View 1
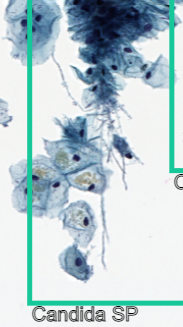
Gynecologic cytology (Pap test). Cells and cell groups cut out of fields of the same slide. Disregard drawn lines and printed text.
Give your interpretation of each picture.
Seen here: Candida spp. (category: organism).
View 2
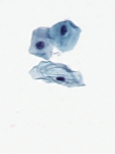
Seen here: intermediate squamous cell(s) (category: normal cellular component).
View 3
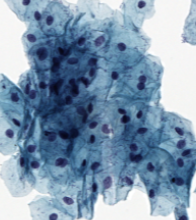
The finding here is intermediate squamous cell(s).
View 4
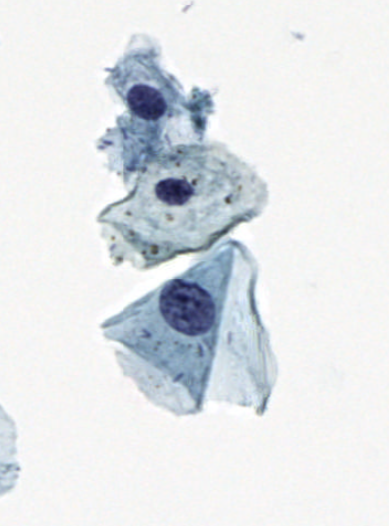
Read as intermediate squamous cell(s).
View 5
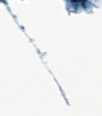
Interpretation: Candida spp.
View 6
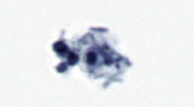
Read as neutrophil(s).
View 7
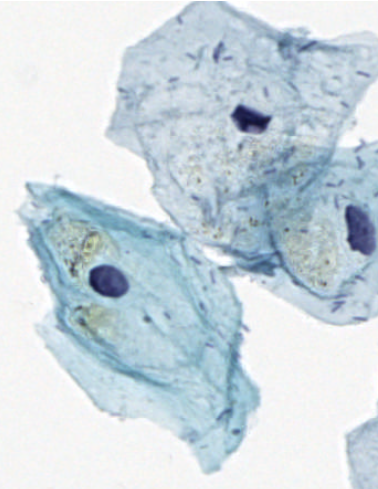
The finding here is intermediate squamous cell(s).
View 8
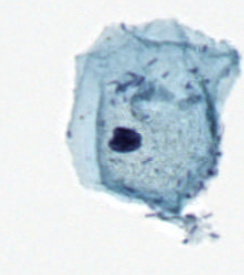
Read as intermediate squamous cell(s).